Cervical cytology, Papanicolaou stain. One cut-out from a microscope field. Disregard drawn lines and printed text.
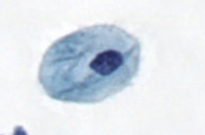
Seen here: intermediate squamous cell(s) (category: normal cellular component).